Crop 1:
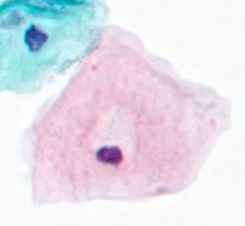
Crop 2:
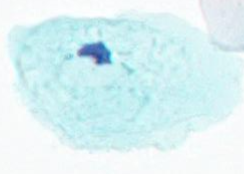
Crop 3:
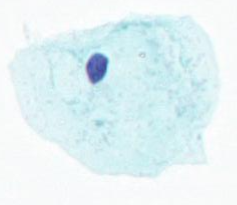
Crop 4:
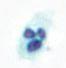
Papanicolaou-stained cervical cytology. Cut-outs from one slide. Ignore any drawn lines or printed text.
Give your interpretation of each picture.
Crop 1: superficial squamous cell(s)
Crop 2: superficial squamous cell(s)
Crop 3: intermediate squamous cell(s)
Crop 4: neutrophil(s)